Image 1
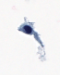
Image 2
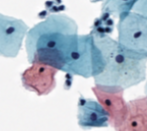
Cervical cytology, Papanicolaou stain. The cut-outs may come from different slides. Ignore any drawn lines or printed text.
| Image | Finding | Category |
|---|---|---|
| 1 | low-grade squamous intraepithelial lesion (LSIL) | epithelial cell abnormality, squamous |
| 2 | intermediate squamous cell(s) | normal cellular component |